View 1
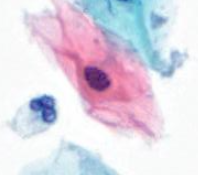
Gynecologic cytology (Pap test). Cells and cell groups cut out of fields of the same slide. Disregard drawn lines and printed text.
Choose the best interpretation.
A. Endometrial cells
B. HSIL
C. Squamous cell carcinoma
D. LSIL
D. LSIL
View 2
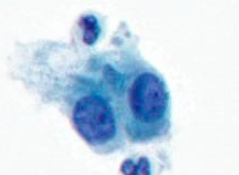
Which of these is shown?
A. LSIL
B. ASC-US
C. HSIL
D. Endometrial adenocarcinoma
A. LSIL